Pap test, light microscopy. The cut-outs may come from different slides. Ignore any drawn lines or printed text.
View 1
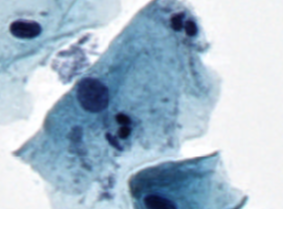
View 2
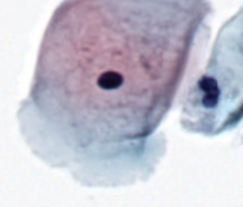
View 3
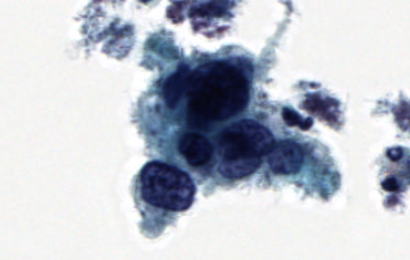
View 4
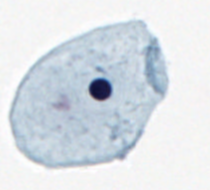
View 1: intermediate squamous cell(s)
View 2: superficial squamous cell(s)
View 3: HSIL
View 4: superficial squamous cell(s)